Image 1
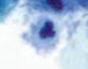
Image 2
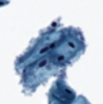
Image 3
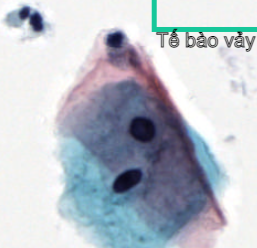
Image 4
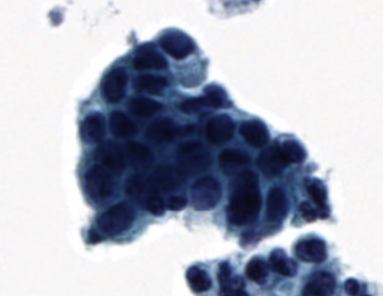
Cervical cytology, Papanicolaou stain.
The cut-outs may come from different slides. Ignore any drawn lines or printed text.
Image 1: neutrophil(s)
Image 2: Gardnerella vaginalis
Image 3: superficial squamous cell(s)
Image 4: endocervical cell(s)